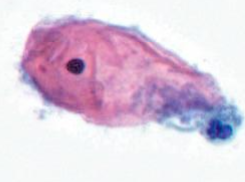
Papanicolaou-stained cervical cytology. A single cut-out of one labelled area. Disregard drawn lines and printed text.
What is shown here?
This shows superficial squamous cell(s).